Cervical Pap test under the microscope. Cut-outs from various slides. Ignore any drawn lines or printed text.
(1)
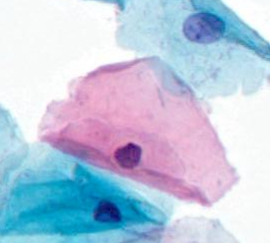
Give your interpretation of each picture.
Superficial squamous cell(s).
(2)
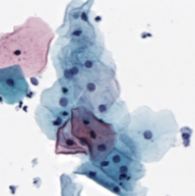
Intermediate squamous cell(s).
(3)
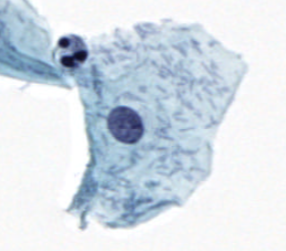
Intermediate squamous cell(s). Category: normal cellular component.
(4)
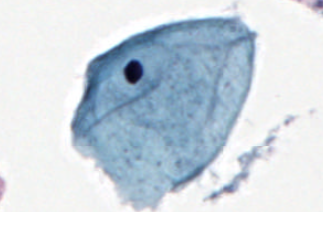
Superficial squamous cell(s).
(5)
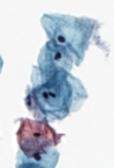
Superficial squamous cell(s).
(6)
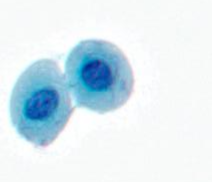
Parabasal cell(s). Category: normal cellular component.